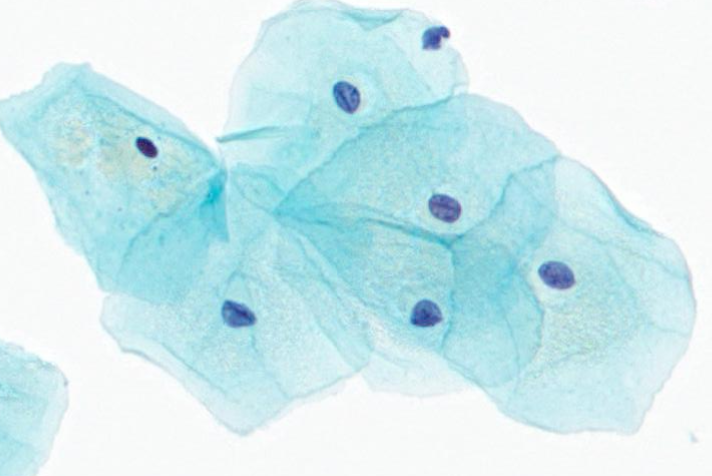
Cervical Pap test under the microscope.
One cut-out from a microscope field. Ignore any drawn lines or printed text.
Intermediate squamous cell(s). Category: normal cellular component.